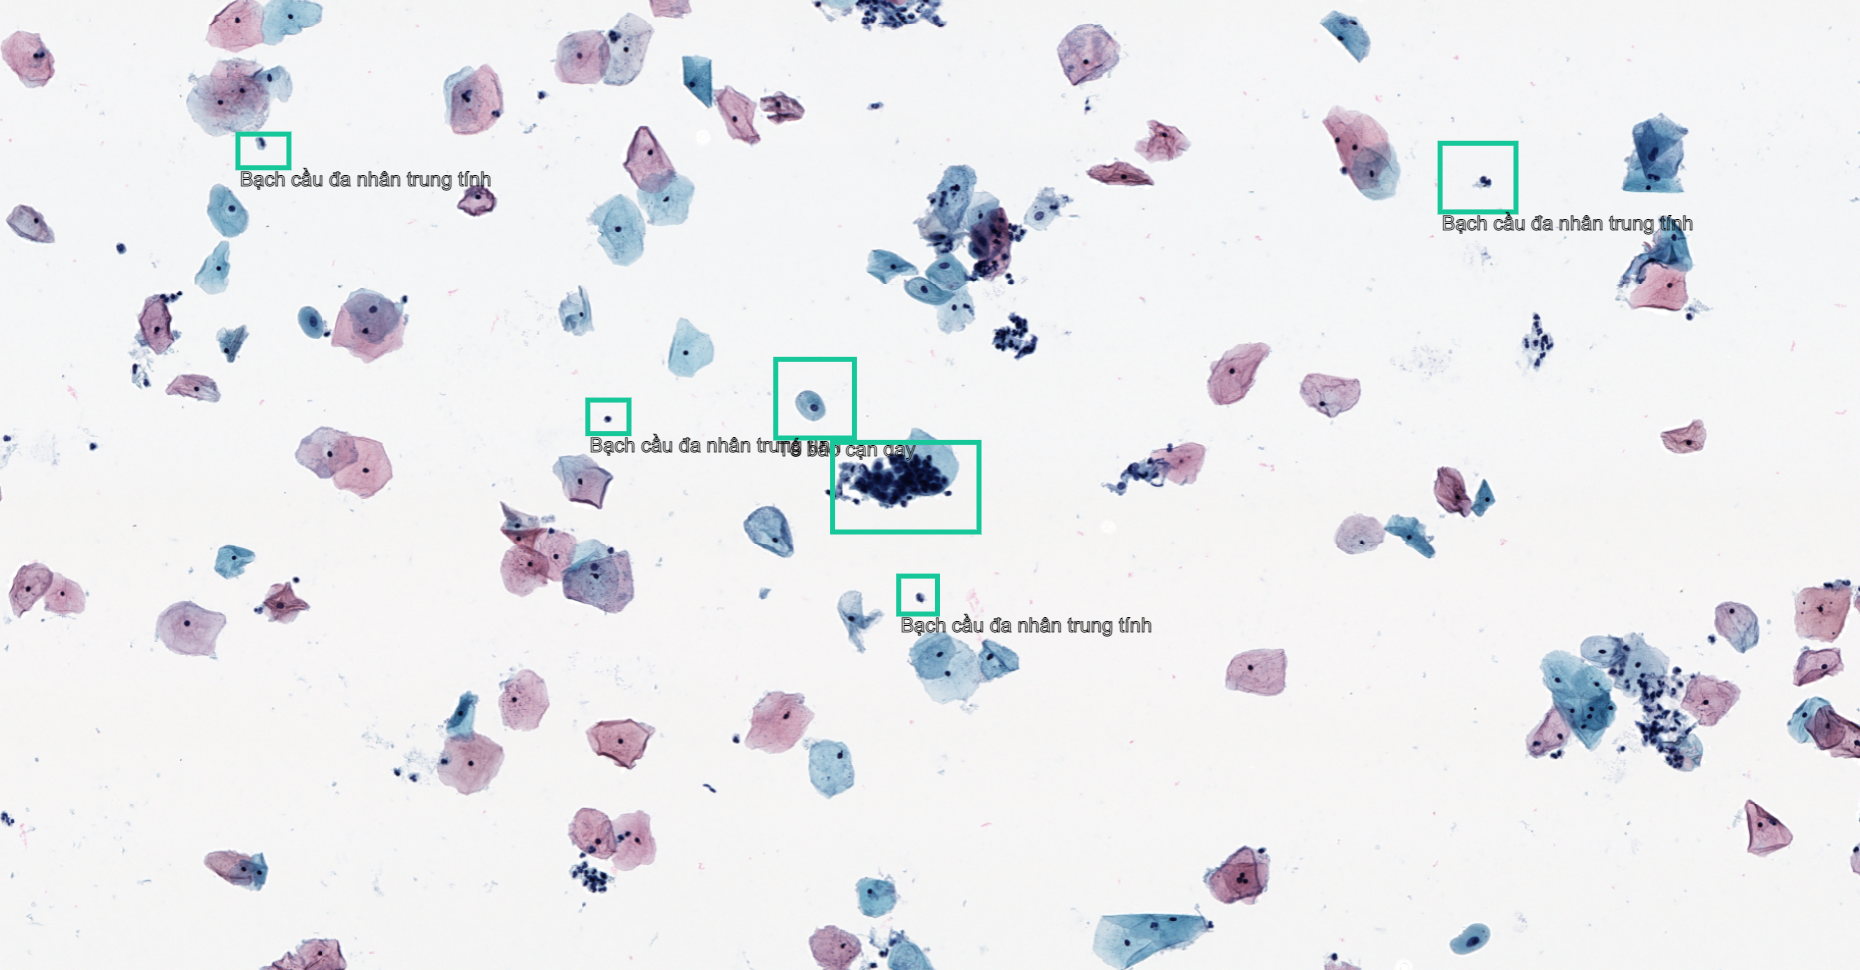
Gynecologic cytology (Pap test).
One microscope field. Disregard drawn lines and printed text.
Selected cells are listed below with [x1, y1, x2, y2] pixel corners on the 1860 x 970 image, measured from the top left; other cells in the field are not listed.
1. Neutrophil(s): [238, 134, 289, 168]
2. Neutrophil(s): [560, 825, 643, 908]
3. Neutrophil(s): [588, 400, 629, 434]
4. Neutrophil(s): [704, 716, 765, 775]
5. Neutrophil(s): [826, 77, 889, 112]
6. Neutrophil(s): [899, 576, 937, 614]
7. Neutrophil(s): [983, 301, 1062, 369]
8. Neutrophil(s): [1440, 143, 1516, 212]
9. Neutrophil(s): [1518, 295, 1564, 394]
10. Neutrophil(s): [1633, 668, 1707, 772]